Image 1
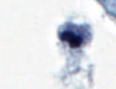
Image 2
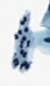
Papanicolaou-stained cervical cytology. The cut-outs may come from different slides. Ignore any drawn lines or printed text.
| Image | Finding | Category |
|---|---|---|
| 1 | neutrophil(s) | - |
| 2 | neutrophil(s) | - |